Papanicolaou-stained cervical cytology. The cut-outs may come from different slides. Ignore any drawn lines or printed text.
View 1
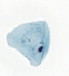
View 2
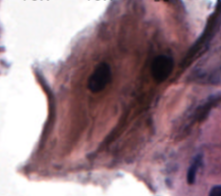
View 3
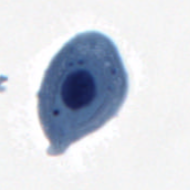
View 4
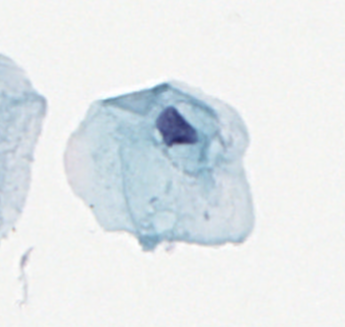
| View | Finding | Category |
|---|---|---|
| 1 | intermediate squamous cell(s) | normal cellular component |
| 2 | superficial squamous cell(s) | normal cellular component |
| 3 | parabasal cell(s) | normal cellular component |
| 4 | intermediate squamous cell(s) | normal cellular component |